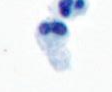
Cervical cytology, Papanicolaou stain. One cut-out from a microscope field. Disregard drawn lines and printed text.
Polymorphonuclear neutrophil(s).